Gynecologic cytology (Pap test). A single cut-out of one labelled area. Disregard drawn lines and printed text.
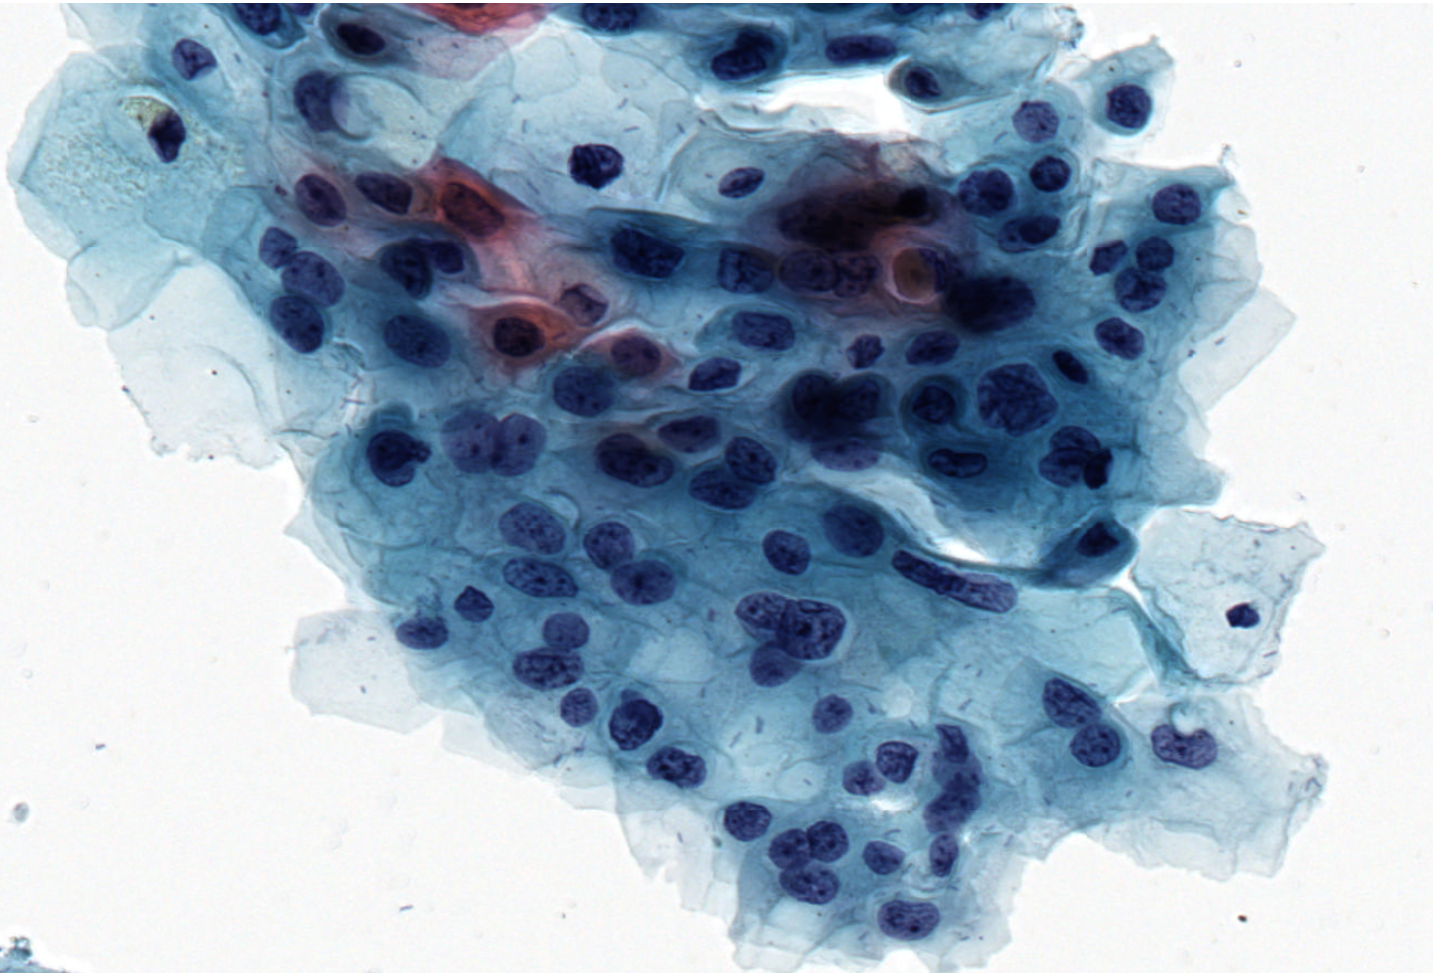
Finding: LSIL
Category: epithelial cell abnormality, squamous